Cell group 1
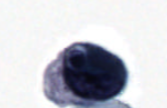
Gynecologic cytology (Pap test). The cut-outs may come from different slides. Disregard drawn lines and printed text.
Finding: high-grade squamous intraepithelial lesion (HSIL)
Category: epithelial cell abnormality, squamous
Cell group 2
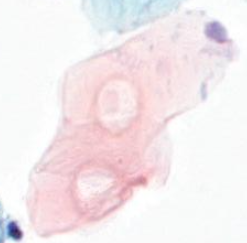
Finding: superficial squamous cell(s)
Category: normal cellular component
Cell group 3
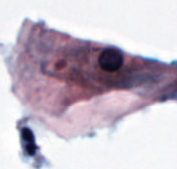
Finding: superficial squamous cell(s)
Category: normal cellular component
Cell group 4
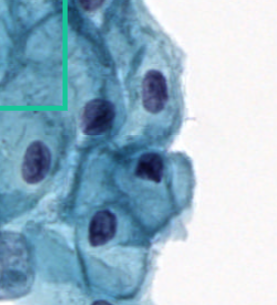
Finding: intermediate squamous cell(s)
Category: normal cellular component
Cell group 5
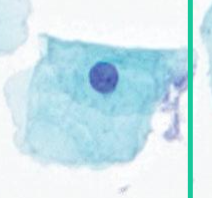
Finding: intermediate squamous cell(s)
Category: normal cellular component
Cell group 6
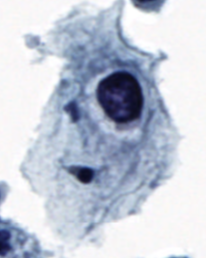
Finding: low-grade squamous intraepithelial lesion (LSIL)
Category: epithelial cell abnormality, squamous